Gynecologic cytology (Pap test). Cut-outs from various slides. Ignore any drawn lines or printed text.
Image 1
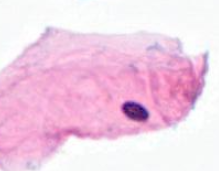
The finding here is superficial squamous cell(s).
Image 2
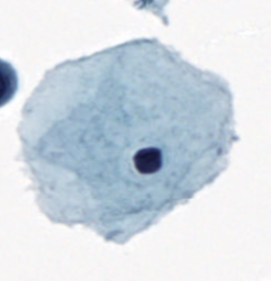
Read as intermediate squamous cell(s).
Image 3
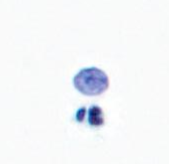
This shows lymphocyte(s).
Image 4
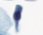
The finding here is endocervical cell(s).
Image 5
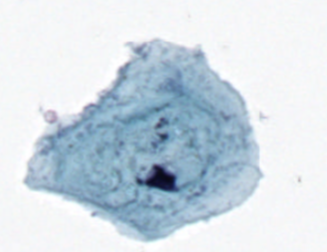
This shows superficial squamous cell(s).
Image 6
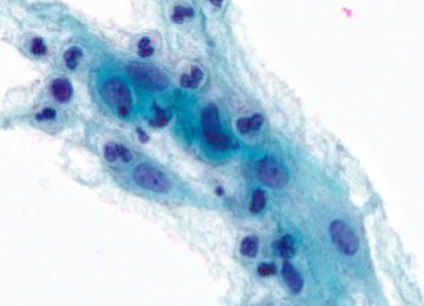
Read as ASC-H.
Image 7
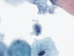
Read as Trichomonas vaginalis.
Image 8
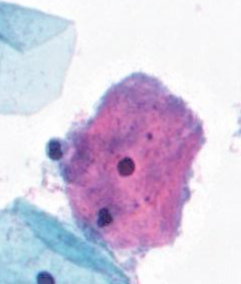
Read as Gardnerella vaginalis (shift in flora suggestive of bacterial vaginosis).